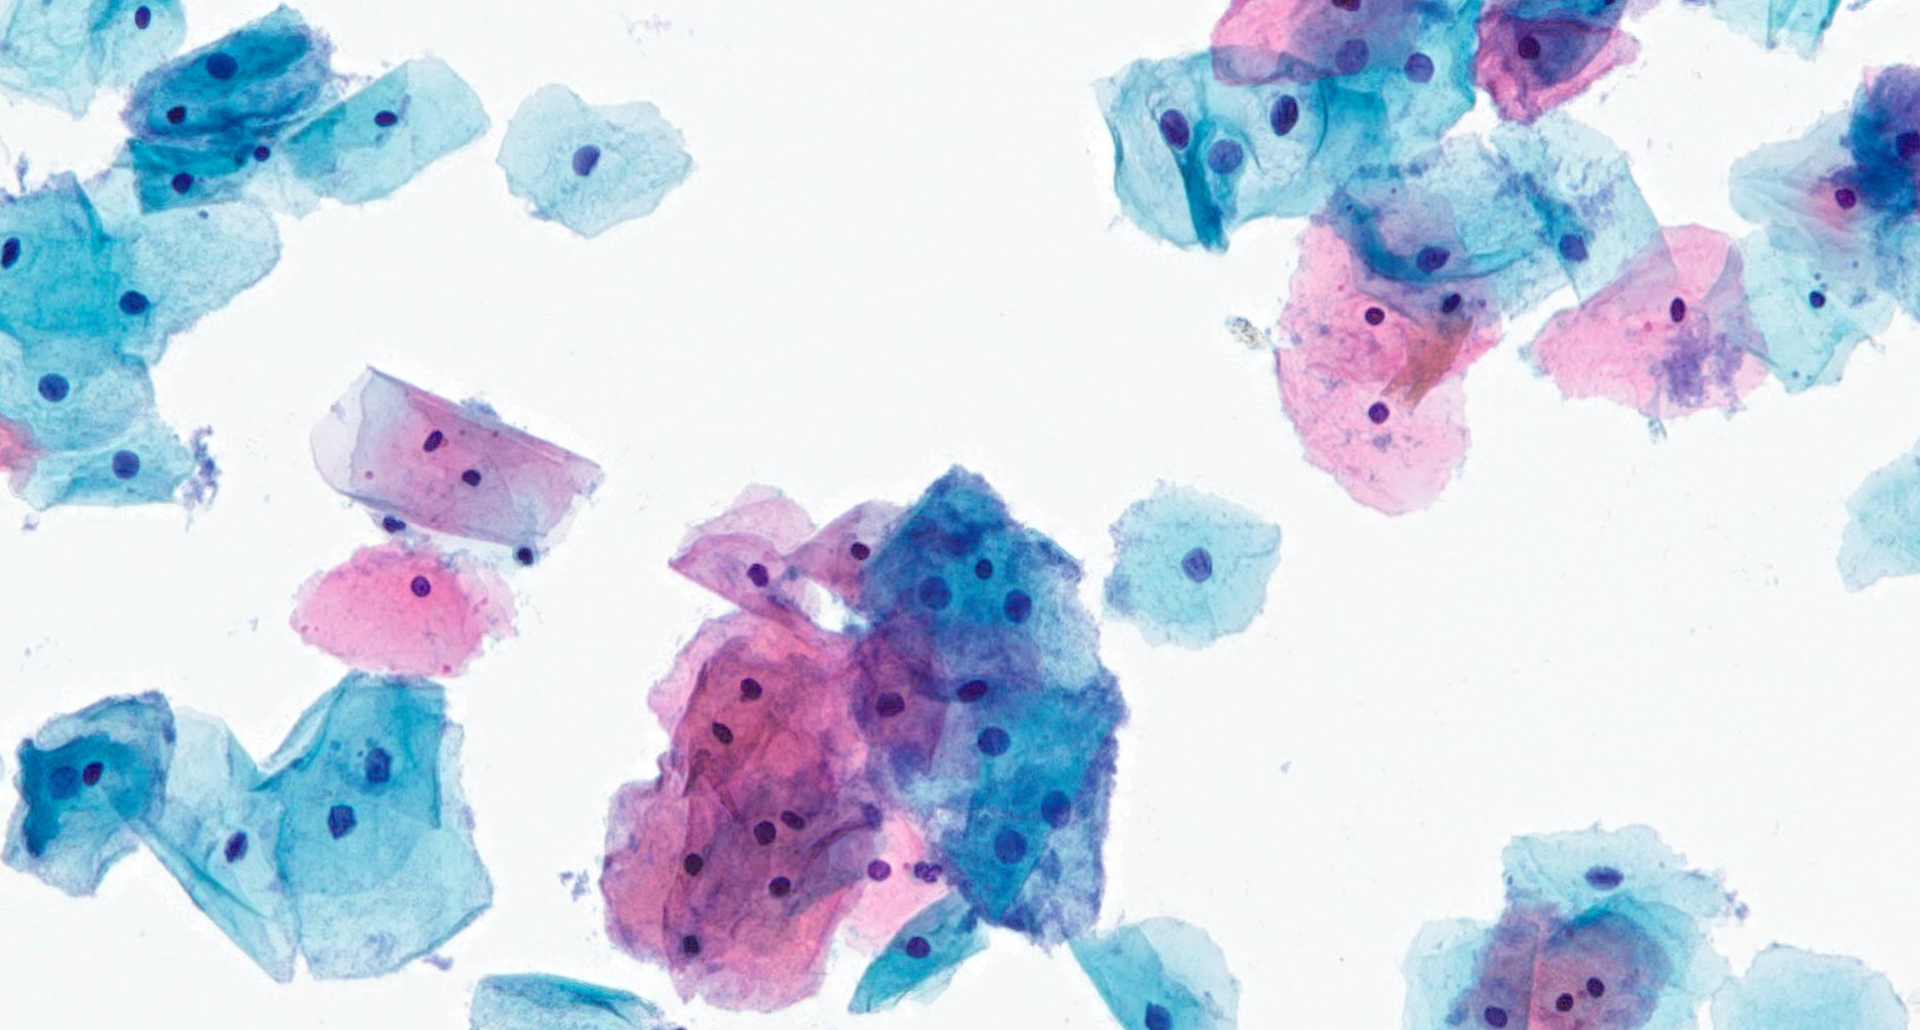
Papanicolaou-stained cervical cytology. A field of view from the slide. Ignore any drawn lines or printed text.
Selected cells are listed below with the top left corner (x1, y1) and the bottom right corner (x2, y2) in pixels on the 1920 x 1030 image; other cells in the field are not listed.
Intermediate squamous cell(s) at x1=106, y1=658, x2=523, y2=1001
Superficial squamous cell(s) at x1=284, y1=40, x2=503, y2=209
Intermediate squamous cell(s) at x1=485, y1=54, x2=711, y2=263
Intermediate squamous cell(s) at x1=1058, y1=22, x2=1358, y2=268
Superficial squamous cell(s) at x1=1530, y1=209, x2=1805, y2=444